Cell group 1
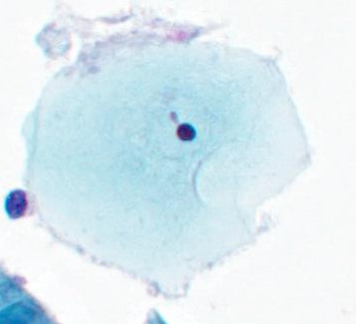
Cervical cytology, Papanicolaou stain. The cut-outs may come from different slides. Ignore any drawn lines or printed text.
Read as superficial squamous cell(s).
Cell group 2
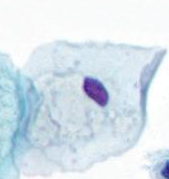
Interpretation: intermediate squamous cell(s).
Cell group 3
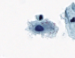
This shows squamous metaplasia.
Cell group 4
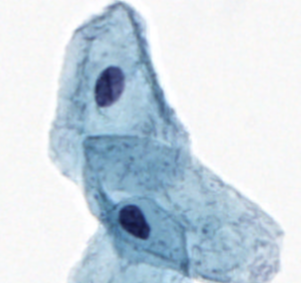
Intermediate squamous cell(s). Category: normal cellular component.
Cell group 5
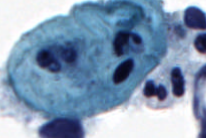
Seen here: superficial squamous cell(s) (category: normal cellular component).
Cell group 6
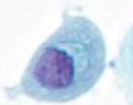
Atypical squamous cells, cannot exclude HSIL (ASC-H). Category: epithelial cell abnormality, squamous.
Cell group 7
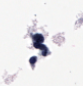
Atypical squamous cells, cannot exclude HSIL (ASC-H). Category: epithelial cell abnormality, squamous.
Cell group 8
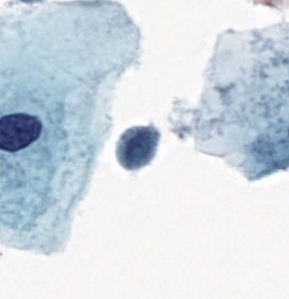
Trichomonas vaginalis. Category: organism.